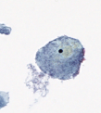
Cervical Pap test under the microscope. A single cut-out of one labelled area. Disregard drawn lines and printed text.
Interpretation: Gardnerella vaginalis.